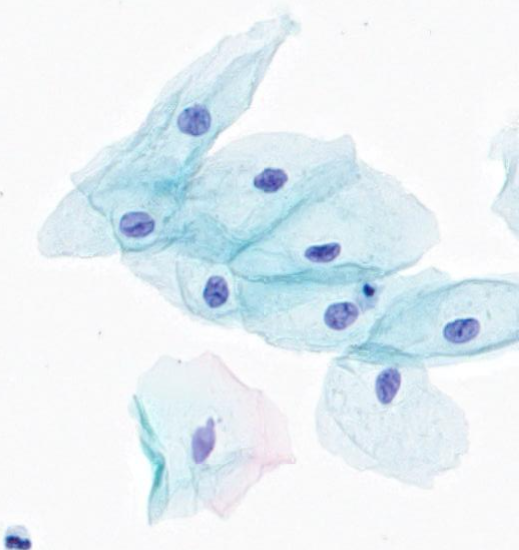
Gynecologic cytology (Pap test).
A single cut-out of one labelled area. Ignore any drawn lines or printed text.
Interpretation: intermediate squamous cell(s).